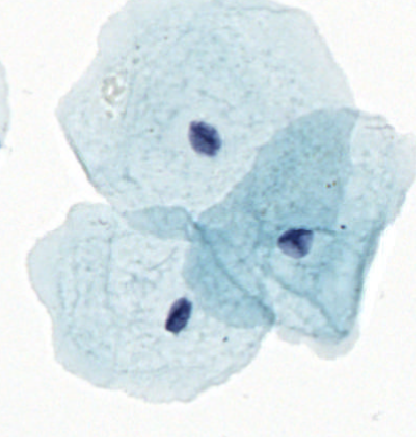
Pap test, light microscopy.
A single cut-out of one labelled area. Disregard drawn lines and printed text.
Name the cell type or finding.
The finding here is intermediate squamous cell(s).